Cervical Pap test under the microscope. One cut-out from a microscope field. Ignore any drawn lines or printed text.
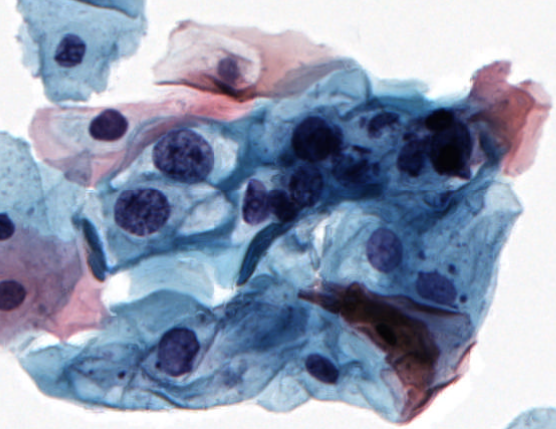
LSIL.